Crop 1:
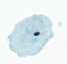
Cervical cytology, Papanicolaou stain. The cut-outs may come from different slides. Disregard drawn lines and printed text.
Finding: superficial squamous cell(s)
Category: normal cellular component
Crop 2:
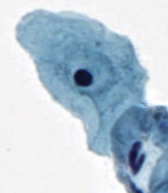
Finding: intermediate squamous cell(s)
Category: normal cellular component
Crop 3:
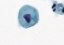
Finding: parabasal cell(s)
Category: normal cellular component
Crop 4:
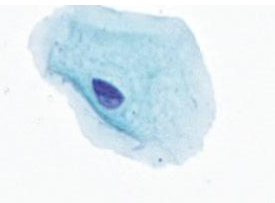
Finding: intermediate squamous cell(s)
Category: normal cellular component